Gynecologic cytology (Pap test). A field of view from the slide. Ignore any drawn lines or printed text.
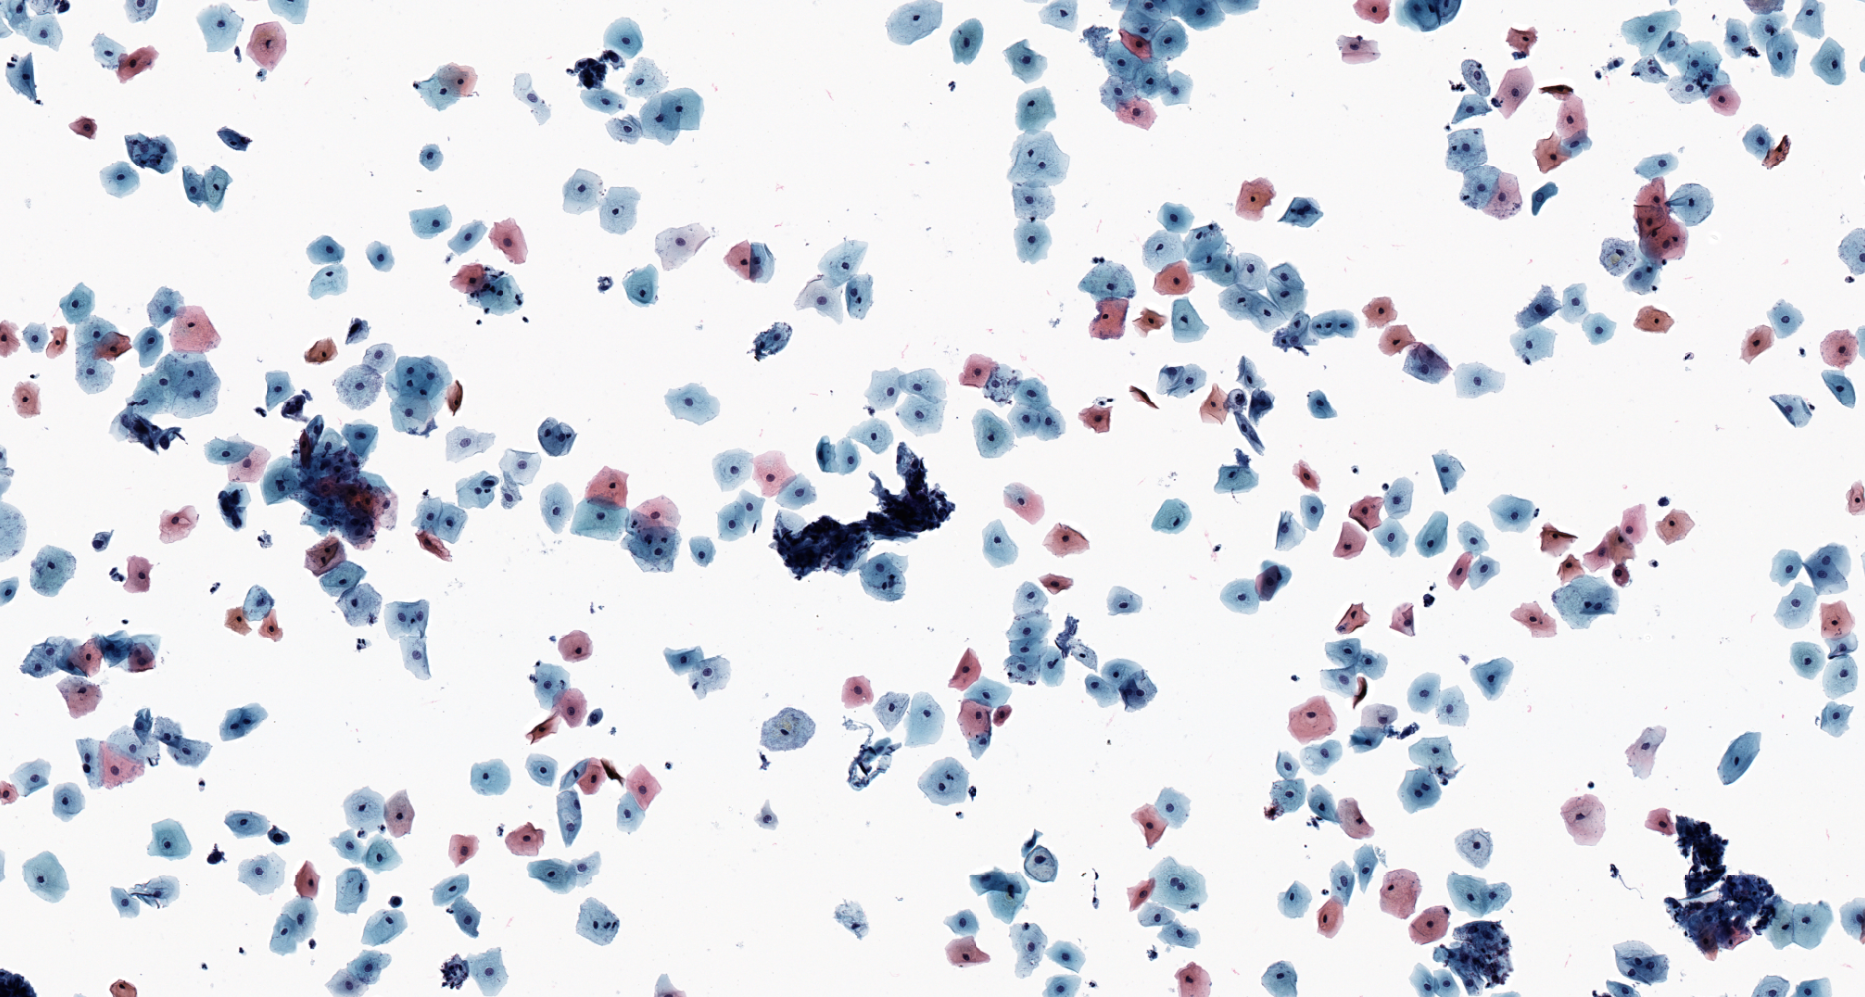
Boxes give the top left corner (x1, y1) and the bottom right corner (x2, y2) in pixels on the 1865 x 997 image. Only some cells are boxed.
1. Endocervical cell(s): x1=726, y1=439, x2=983, y2=592